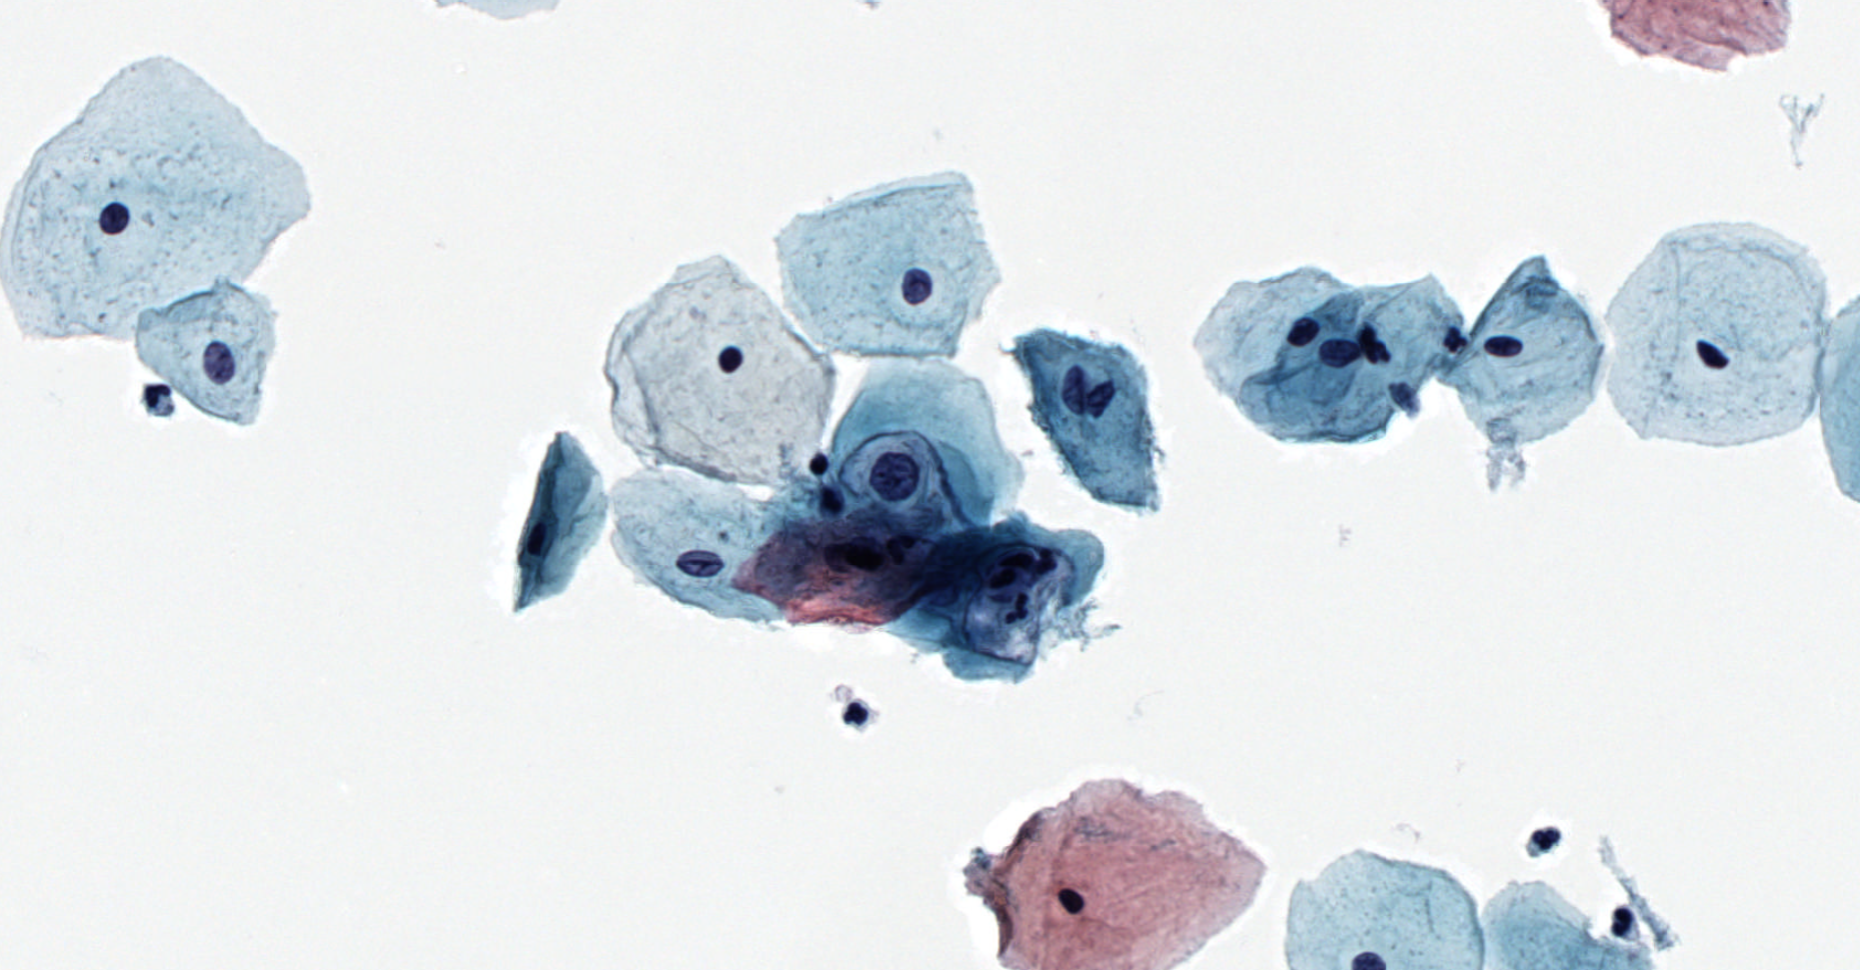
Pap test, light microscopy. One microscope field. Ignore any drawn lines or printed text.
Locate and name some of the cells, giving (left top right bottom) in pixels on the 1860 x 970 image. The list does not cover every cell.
Intermediate squamous cell(s) at (7 52 394 443)
Intermediate squamous cell(s) at (573 235 861 527)
Intermediate squamous cell(s) at (747 176 1045 401)
Low-grade squamous intraepithelial lesion (LSIL) at (827 403 984 560)
Intermediate squamous cell(s) at (1232 240 1567 477)
Intermediate squamous cell(s) at (1600 201 1834 474)